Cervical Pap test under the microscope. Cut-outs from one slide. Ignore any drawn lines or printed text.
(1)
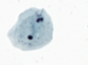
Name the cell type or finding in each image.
The finding here is superficial squamous cell(s).
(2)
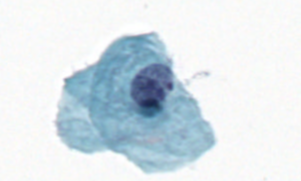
Intermediate squamous cell(s). Category: normal cellular component.
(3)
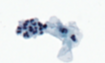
The finding here is neutrophil(s).
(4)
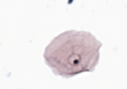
This shows superficial squamous cell(s).
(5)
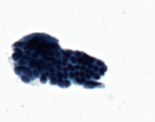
Seen here: endocervical cell(s) (category: normal cellular component).